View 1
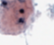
Cervical cytology, Papanicolaou stain.
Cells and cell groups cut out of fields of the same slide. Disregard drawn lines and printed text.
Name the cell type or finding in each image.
Seen here: superficial squamous cell(s) (category: normal cellular component).
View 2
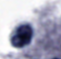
The finding here is polymorphonuclear neutrophil(s).
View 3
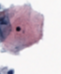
Read as superficial squamous cell(s).
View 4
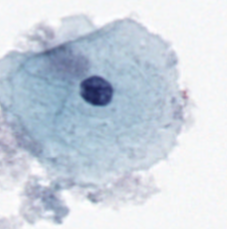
Seen here: intermediate squamous cell(s) (category: normal cellular component).
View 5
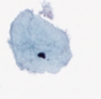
Read as superficial squamous cell(s).
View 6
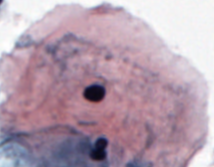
The finding here is superficial squamous cell(s).
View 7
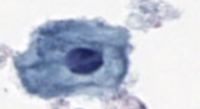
Intermediate squamous cell(s).
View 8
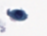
This shows parabasal cell(s).